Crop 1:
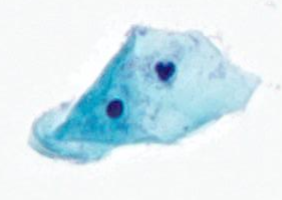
Cervical Pap test under the microscope.
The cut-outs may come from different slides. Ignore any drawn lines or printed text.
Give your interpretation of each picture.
Read as superficial squamous cell(s).
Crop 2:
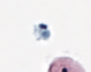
This shows Trichomonas vaginalis.
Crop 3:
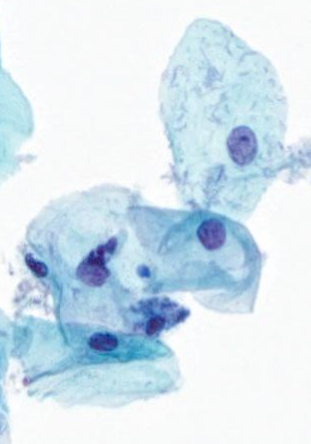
The finding here is intermediate squamous cell(s).
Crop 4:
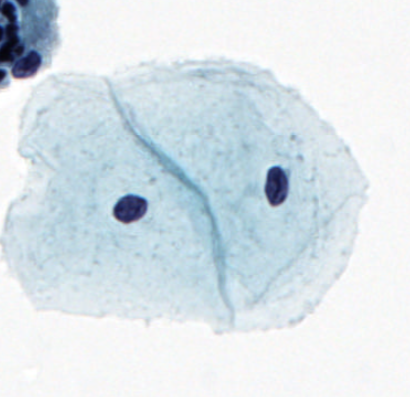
Interpretation: intermediate squamous cell(s).
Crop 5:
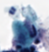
Interpretation: squamous metaplasia.